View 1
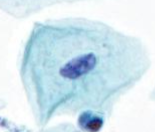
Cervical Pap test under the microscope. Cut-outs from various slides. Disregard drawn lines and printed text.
Finding: intermediate squamous cell(s)
Category: normal cellular component
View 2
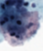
Finding: Gardnerella vaginalis
Category: organism
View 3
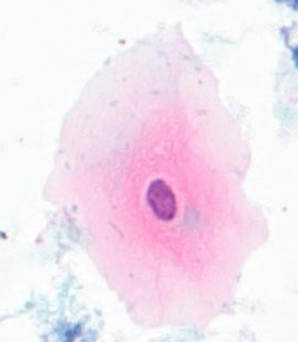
Finding: superficial squamous cell(s)
Category: normal cellular component
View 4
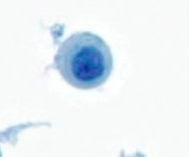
Finding: parabasal cell(s)
Category: normal cellular component
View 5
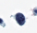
Finding: ASC-H
Category: epithelial cell abnormality, squamous
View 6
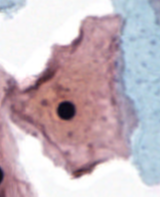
Finding: superficial squamous cell(s)
Category: normal cellular component
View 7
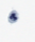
Finding: neutrophil(s)
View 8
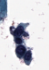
Finding: atypical glandular cells, NOS
Category: epithelial cell abnormality, glandular